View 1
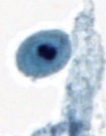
Pap test, light microscopy.
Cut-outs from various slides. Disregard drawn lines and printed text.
Finding: parabasal cell(s)
Category: normal cellular component
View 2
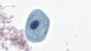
Finding: parabasal cell(s)
Category: normal cellular component
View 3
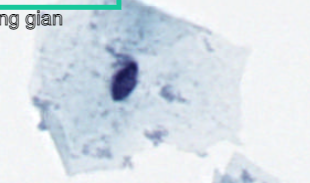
Finding: superficial squamous cell(s)
Category: normal cellular component
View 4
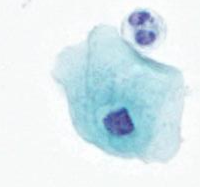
Finding: intermediate squamous cell(s)
Category: normal cellular component
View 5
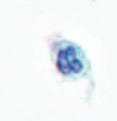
Finding: polymorphonuclear neutrophil(s)